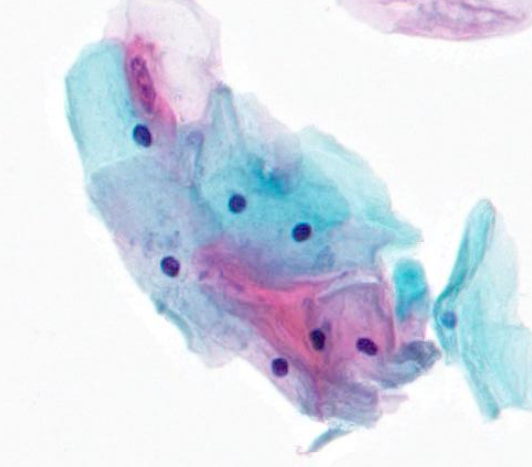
Papanicolaou-stained cervical cytology.
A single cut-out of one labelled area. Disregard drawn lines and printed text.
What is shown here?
Superficial squamous cell(s). Category: normal cellular component.